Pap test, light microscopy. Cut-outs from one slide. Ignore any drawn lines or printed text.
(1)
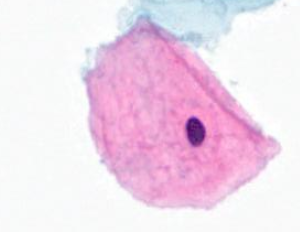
{"finding": "superficial squamous cell(s)", "category": "normal cellular component"}
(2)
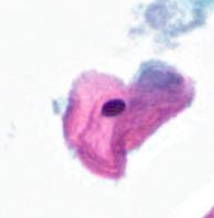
{"finding": "superficial squamous cell(s)", "category": "normal cellular component"}
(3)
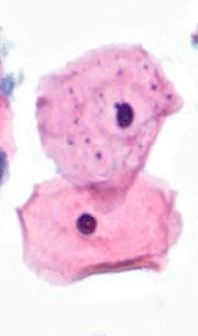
{"finding": "superficial squamous cell(s)", "category": "normal cellular component"}